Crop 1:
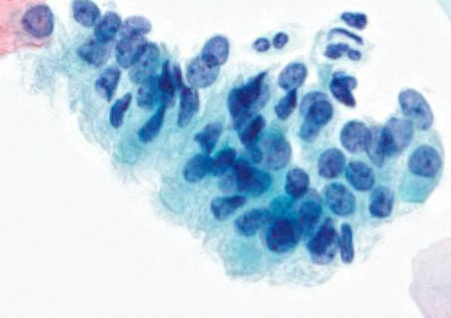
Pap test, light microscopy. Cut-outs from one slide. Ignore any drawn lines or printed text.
Interpretation: endocervical glandular cell(s).
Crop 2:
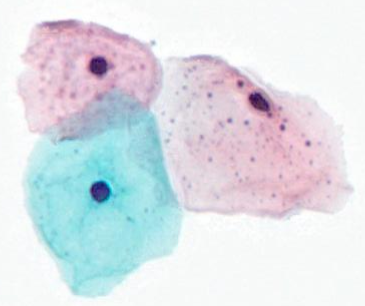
Superficial squamous cell(s).
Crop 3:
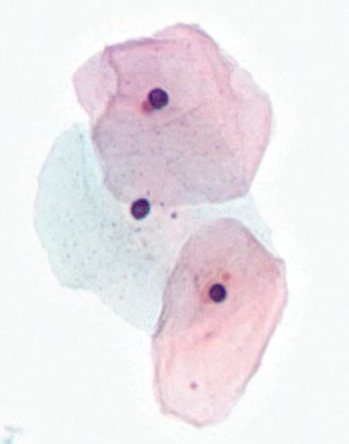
The finding here is superficial squamous cell(s).
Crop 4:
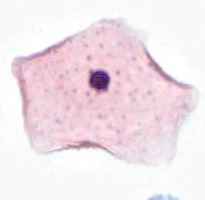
Seen here: superficial squamous cell(s) (category: normal cellular component).
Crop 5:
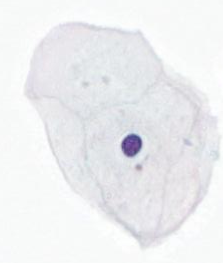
This shows superficial squamous cell(s).
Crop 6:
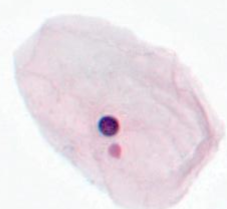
Read as superficial squamous cell(s).
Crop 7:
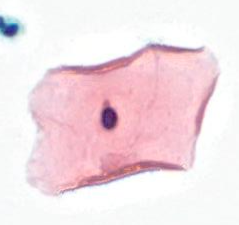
Seen here: superficial squamous cell(s) (category: normal cellular component).
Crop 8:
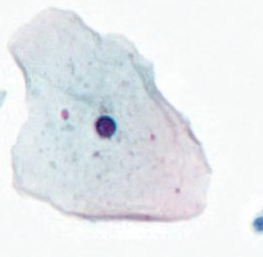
Seen here: superficial squamous cell(s) (category: normal cellular component).